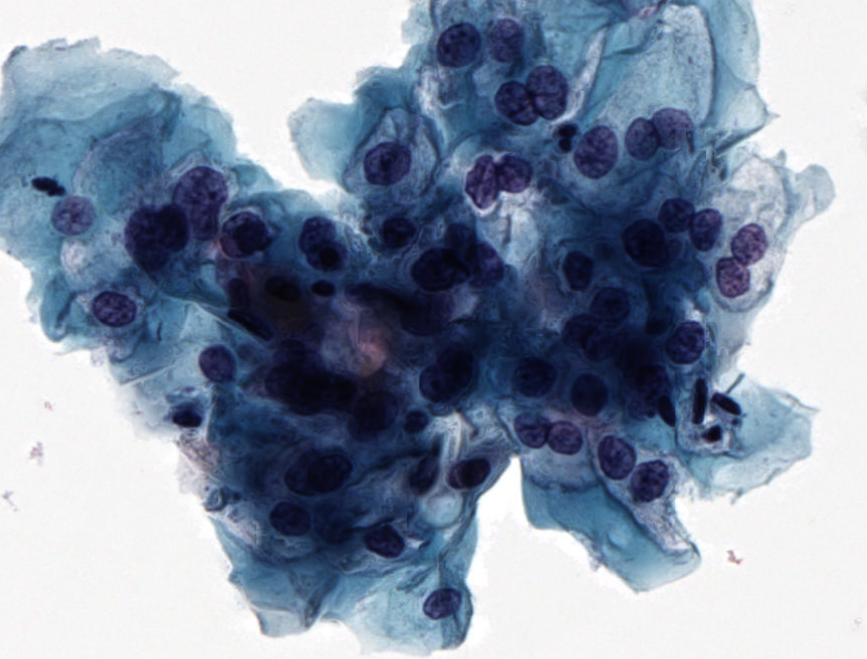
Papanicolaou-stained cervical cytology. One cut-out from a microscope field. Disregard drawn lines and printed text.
Low-grade squamous intraepithelial lesion (LSIL).